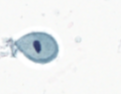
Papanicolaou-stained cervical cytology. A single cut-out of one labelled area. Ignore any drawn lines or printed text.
The finding here is parabasal cell(s).